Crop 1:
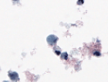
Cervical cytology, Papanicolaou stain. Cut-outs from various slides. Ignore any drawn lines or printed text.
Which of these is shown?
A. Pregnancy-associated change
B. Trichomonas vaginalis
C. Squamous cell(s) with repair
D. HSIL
B. Trichomonas vaginalis
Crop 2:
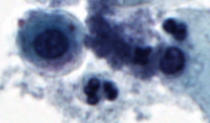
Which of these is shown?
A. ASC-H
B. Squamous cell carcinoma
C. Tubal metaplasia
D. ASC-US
A. ASC-H
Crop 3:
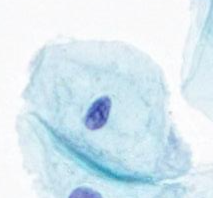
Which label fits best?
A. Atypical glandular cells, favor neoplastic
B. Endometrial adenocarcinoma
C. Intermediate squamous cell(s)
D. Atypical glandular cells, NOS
C. Intermediate squamous cell(s)